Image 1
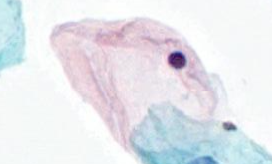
Papanicolaou-stained cervical cytology.
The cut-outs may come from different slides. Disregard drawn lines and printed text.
Superficial squamous cell(s).
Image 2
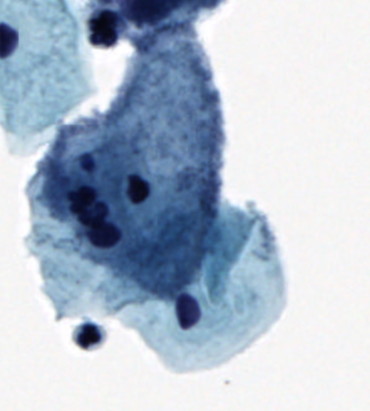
Intermediate squamous cell(s).
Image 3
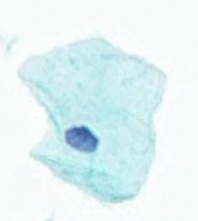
This shows intermediate squamous cell(s).